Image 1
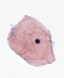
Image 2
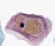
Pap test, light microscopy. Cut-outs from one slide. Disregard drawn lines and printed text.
{"image_1": "superficial squamous cell(s)", "image_2": "superficial squamous cell(s)"}